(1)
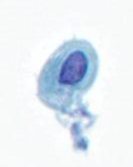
Papanicolaou-stained cervical cytology.
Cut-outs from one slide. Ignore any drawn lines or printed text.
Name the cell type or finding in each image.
Interpretation: squamous metaplasia.
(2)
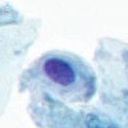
Read as squamous metaplasia.
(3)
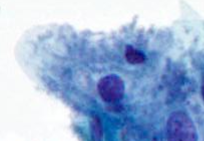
Interpretation: Gardnerella vaginalis.
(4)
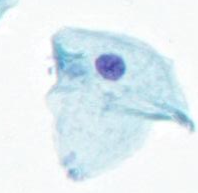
Intermediate squamous cell(s). Category: normal cellular component.